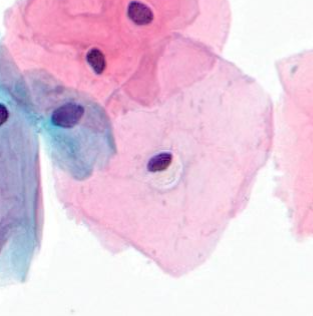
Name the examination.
Pap test, light microscopy.
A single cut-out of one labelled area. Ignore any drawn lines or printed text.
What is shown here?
Read as superficial squamous cell(s).